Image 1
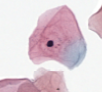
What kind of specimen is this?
Gynecologic cytology (Pap test).
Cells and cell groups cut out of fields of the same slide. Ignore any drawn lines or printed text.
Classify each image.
Read as superficial squamous cell(s).
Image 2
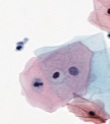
Interpretation: superficial squamous cell(s).
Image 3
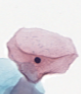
This shows superficial squamous cell(s).
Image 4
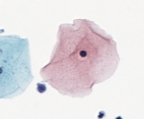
Read as superficial squamous cell(s).